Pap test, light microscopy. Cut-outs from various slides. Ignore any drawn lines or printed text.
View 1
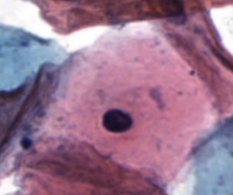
The finding here is superficial squamous cell(s).
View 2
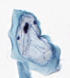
Seen here: LSIL (category: epithelial cell abnormality, squamous).
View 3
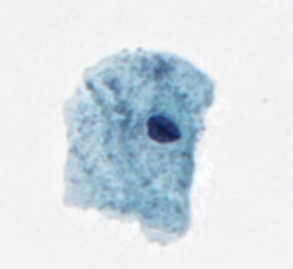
Seen here: intermediate squamous cell(s) (category: normal cellular component).
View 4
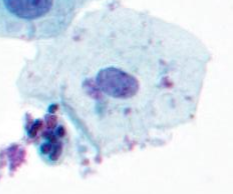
Interpretation: intermediate squamous cell(s).
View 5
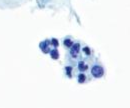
This shows neutrophil(s).
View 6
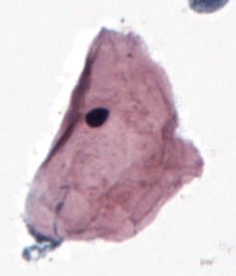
The finding here is superficial squamous cell(s).